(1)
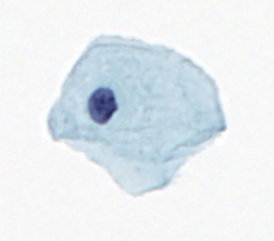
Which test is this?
Gynecologic cytology (Pap test).
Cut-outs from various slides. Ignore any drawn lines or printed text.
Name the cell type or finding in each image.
The finding here is intermediate squamous cell(s).
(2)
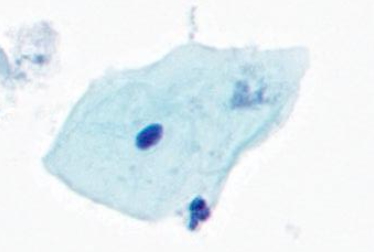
Seen here: superficial squamous cell(s) (category: normal cellular component).